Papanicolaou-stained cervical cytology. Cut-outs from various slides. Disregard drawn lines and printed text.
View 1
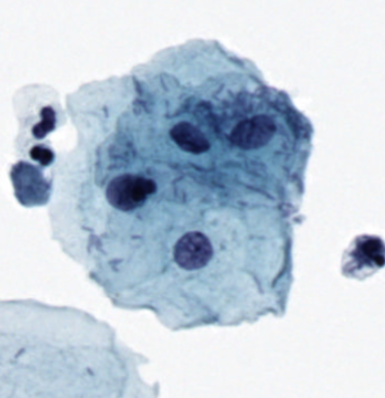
This shows intermediate squamous cell(s).
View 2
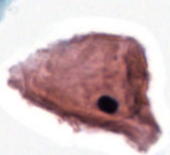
The finding here is superficial squamous cell(s).
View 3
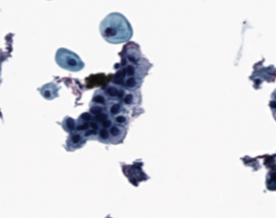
Endocervical glandular cell(s). Category: normal cellular component.
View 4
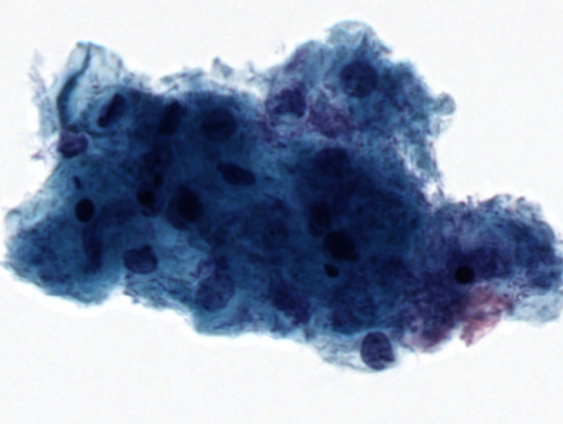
The finding here is squamous cell(s) with repair.
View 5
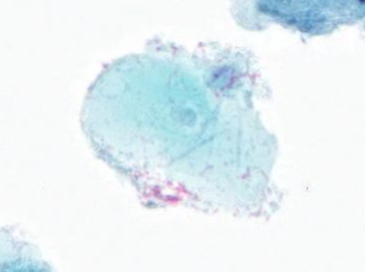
Interpretation: superficial squamous cell(s).